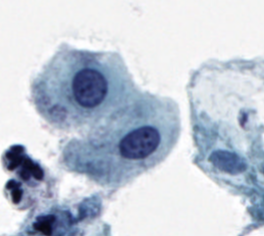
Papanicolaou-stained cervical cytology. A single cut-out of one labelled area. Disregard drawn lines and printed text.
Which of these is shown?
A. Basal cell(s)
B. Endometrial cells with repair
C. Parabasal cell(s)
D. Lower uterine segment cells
C. Parabasal cell(s)